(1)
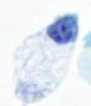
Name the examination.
Pap test, light microscopy.
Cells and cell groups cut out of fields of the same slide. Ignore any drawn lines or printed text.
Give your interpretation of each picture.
Endocervical cell(s). Category: normal cellular component.
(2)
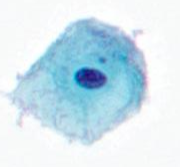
Read as intermediate squamous cell(s).
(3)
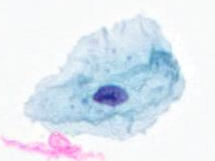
Intermediate squamous cell(s). Category: normal cellular component.